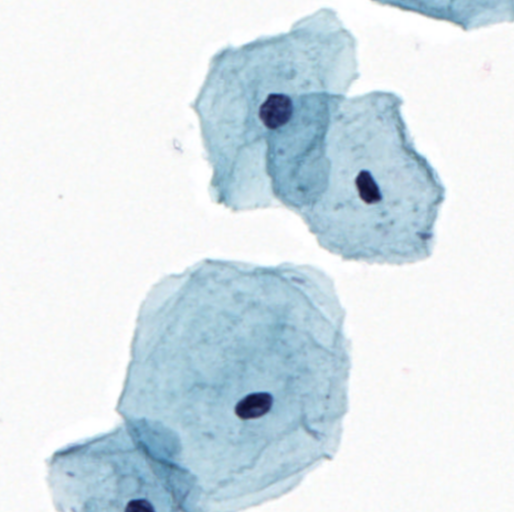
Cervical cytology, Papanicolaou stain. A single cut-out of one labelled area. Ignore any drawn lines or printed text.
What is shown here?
This shows intermediate squamous cell(s).